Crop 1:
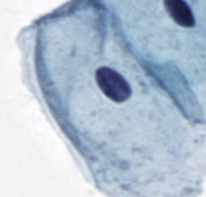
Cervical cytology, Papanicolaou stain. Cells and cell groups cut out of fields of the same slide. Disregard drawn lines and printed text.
{"finding": "superficial squamous cell(s)", "category": "normal cellular component"}
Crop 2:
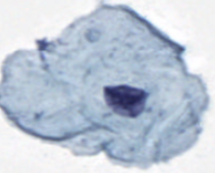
{"finding": "intermediate squamous cell(s)", "category": "normal cellular component"}